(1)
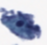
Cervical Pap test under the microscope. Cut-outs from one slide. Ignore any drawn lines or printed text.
Interpretation: Gardnerella vaginalis.
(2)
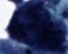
Gardnerella vaginalis.
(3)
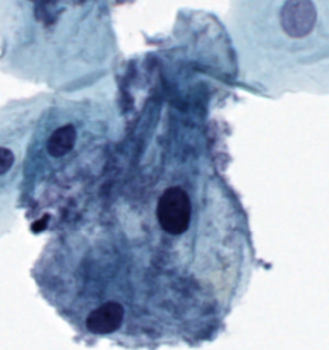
Interpretation: Gardnerella vaginalis.
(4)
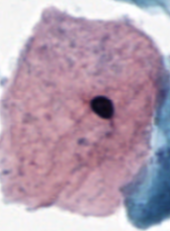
Read as superficial squamous cell(s).
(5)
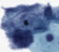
Seen here: Gardnerella vaginalis (category: organism).
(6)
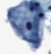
Gardnerella vaginalis. Category: organism.